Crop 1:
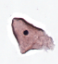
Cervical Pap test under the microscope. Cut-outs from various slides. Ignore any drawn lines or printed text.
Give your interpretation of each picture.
Superficial squamous cell(s). Category: normal cellular component.
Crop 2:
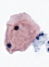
Superficial squamous cell(s).